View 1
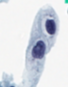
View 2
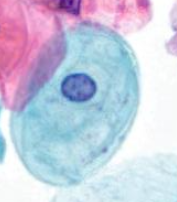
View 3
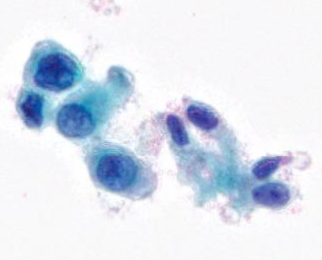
Pap test, light microscopy.
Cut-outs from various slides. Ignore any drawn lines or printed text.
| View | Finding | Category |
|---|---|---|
| 1 | low-grade squamous intraepithelial lesion (LSIL) | epithelial cell abnormality, squamous |
| 2 | intermediate squamous cell(s) | normal cellular component |
| 3 | high-grade squamous intraepithelial lesion (HSIL) | epithelial cell abnormality, squamous |